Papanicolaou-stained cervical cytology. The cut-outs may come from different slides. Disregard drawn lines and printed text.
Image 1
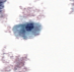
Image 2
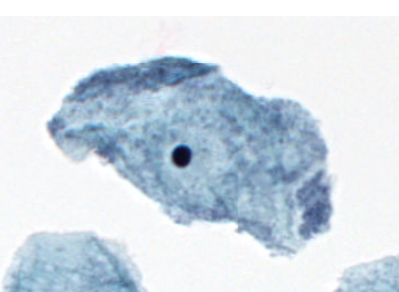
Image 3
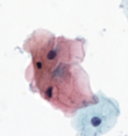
Image 1: squamous metaplasia
Image 2: shift in flora suggestive of bacterial vaginosis
Image 3: superficial squamous cell(s)